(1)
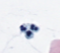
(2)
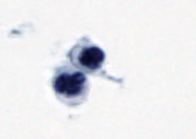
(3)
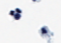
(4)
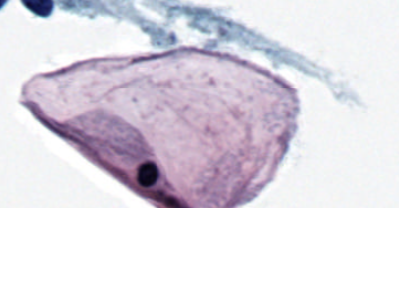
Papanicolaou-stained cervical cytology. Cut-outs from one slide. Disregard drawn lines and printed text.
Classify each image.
Image 1: neutrophil(s)
Image 2: neutrophil(s)
Image 3: neutrophil(s)
Image 4: superficial squamous cell(s)